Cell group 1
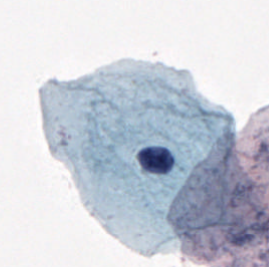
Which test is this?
Pap test, light microscopy.
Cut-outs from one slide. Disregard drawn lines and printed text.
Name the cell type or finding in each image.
Read as intermediate squamous cell(s).
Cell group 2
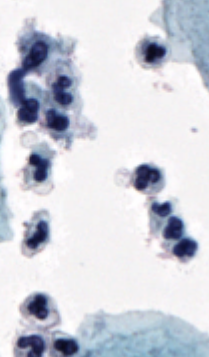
This shows polymorphonuclear neutrophil(s).
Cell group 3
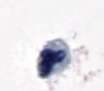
The finding here is polymorphonuclear neutrophil(s).
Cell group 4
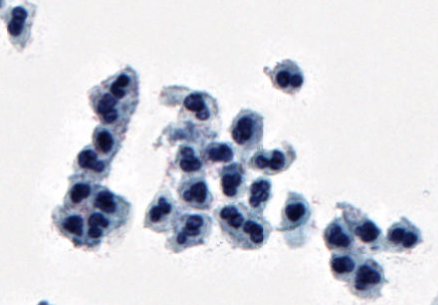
Read as polymorphonuclear neutrophil(s).
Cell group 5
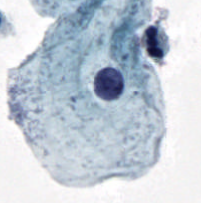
Seen here: intermediate squamous cell(s) (category: normal cellular component).